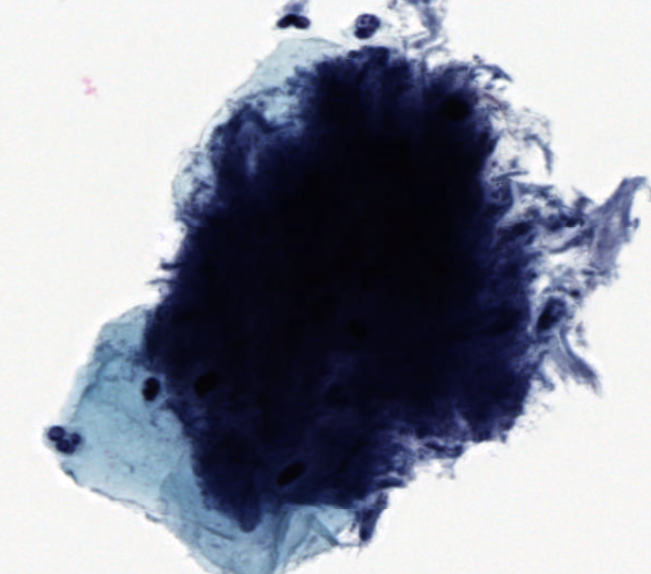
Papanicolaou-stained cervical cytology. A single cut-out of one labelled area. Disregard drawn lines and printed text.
The finding here is Actinomyces spp.